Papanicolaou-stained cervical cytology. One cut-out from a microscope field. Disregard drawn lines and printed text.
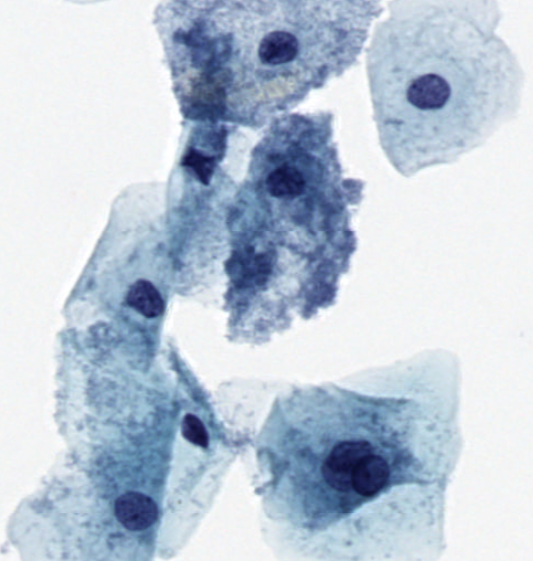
Seen here: Gardnerella vaginalis (category: organism).